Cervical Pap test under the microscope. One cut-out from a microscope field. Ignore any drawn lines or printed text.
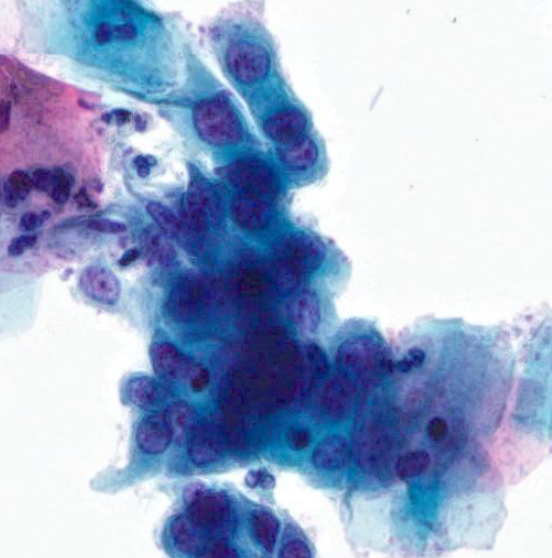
This shows endocervical cells with repair.